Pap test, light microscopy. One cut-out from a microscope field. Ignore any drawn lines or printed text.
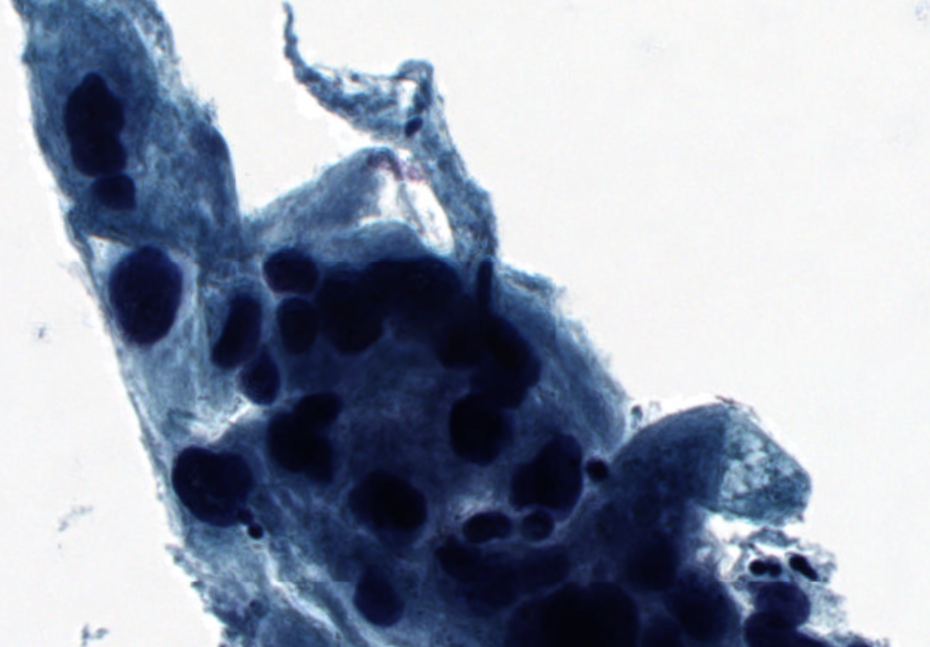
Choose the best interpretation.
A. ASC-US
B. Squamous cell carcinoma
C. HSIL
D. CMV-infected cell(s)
C. HSIL